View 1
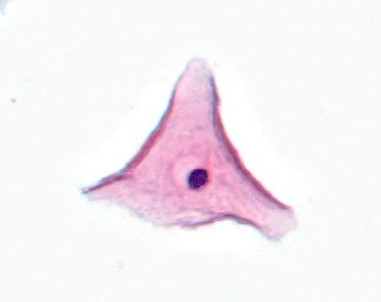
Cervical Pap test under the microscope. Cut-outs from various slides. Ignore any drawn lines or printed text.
Finding: superficial squamous cell(s)
Category: normal cellular component
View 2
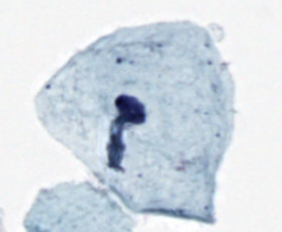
Finding: superficial squamous cell(s)
Category: normal cellular component